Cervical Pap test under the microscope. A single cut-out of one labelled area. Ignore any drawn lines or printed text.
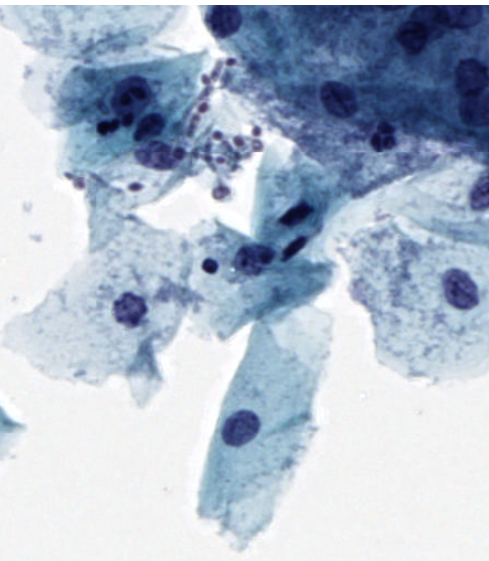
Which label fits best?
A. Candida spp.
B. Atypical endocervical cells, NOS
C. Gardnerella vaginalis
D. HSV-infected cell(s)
A. Candida spp.